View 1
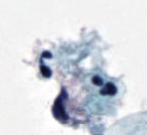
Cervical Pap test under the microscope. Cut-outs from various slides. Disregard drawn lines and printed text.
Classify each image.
This shows polymorphonuclear neutrophil(s).
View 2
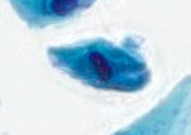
This shows intermediate squamous cell(s).
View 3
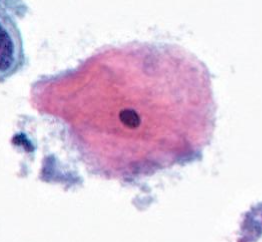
Superficial squamous cell(s). Category: normal cellular component.
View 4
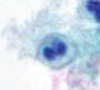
Interpretation: polymorphonuclear neutrophil(s).
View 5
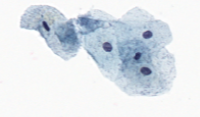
Intermediate squamous cell(s). Category: normal cellular component.